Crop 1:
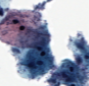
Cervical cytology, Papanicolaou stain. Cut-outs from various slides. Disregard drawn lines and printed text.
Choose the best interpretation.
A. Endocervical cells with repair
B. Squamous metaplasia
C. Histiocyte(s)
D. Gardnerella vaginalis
D. Gardnerella vaginalis
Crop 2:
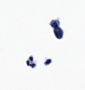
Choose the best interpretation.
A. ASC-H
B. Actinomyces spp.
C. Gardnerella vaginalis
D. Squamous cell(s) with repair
A. ASC-H
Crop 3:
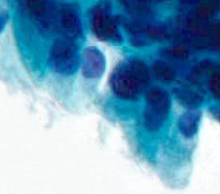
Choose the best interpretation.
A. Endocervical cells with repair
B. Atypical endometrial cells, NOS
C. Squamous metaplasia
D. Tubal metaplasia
C. Squamous metaplasia